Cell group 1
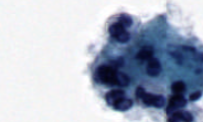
Cervical cytology, Papanicolaou stain.
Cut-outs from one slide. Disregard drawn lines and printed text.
The finding here is polymorphonuclear neutrophil(s).
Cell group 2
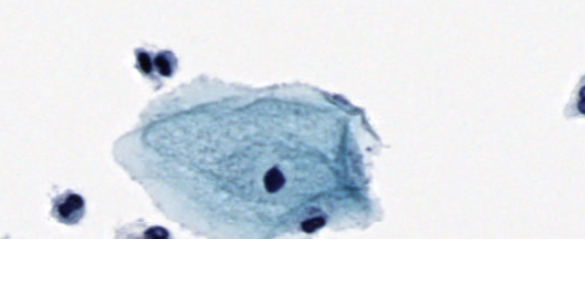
Superficial squamous cell(s).
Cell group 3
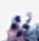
This shows polymorphonuclear neutrophil(s).
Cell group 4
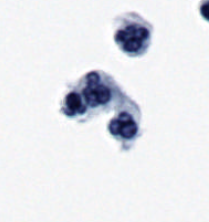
The finding here is polymorphonuclear neutrophil(s).